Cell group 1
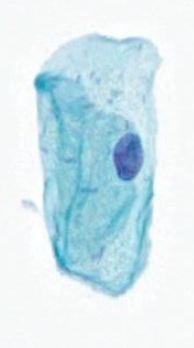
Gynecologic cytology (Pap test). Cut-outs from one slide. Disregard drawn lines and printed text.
{"finding": "intermediate squamous cell(s)", "category": "normal cellular component"}
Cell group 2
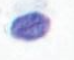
{"finding": "lymphocyte(s)"}
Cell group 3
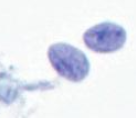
{"finding": "lymphocyte(s)"}
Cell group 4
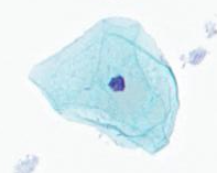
{"finding": "intermediate squamous cell(s)", "category": "normal cellular component"}
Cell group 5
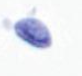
{"finding": "lymphocyte(s)"}
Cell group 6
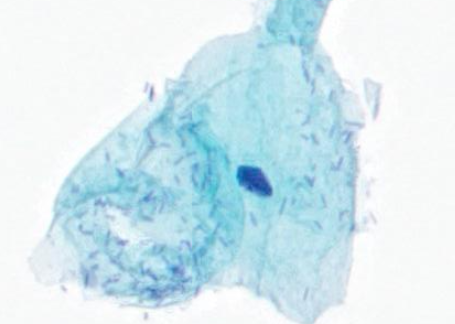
{"finding": "superficial squamous cell(s)", "category": "normal cellular component"}